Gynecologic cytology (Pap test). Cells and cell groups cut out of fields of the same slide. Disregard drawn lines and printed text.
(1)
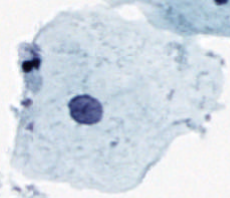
Seen here: intermediate squamous cell(s) (category: normal cellular component).
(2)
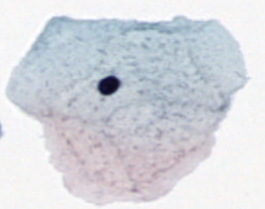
Superficial squamous cell(s).
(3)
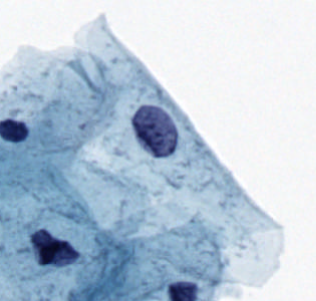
Seen here: intermediate squamous cell(s) (category: normal cellular component).
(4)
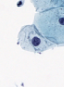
This shows intermediate squamous cell(s).
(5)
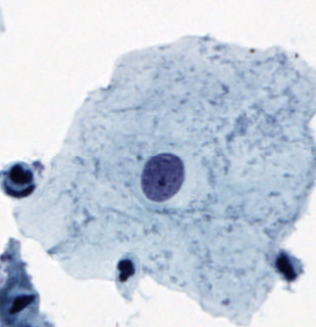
The finding here is intermediate squamous cell(s).
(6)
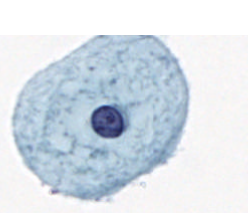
The finding here is intermediate squamous cell(s).